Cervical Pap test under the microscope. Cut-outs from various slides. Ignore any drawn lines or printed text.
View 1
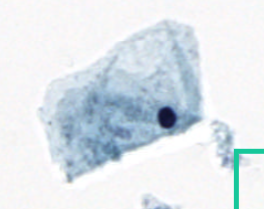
{"finding": "superficial squamous cell(s)", "category": "normal cellular component"}
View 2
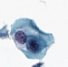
{"finding": "intermediate squamous cell(s)", "category": "normal cellular component"}